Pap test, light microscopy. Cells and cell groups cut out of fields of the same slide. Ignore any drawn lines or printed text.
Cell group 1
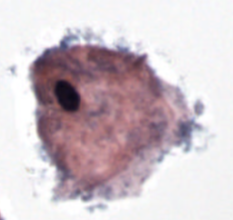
Read as superficial squamous cell(s).
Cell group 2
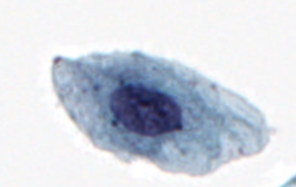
The finding here is atypical squamous cells of undetermined significance (ASC-US).
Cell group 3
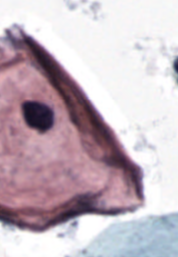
Superficial squamous cell(s).